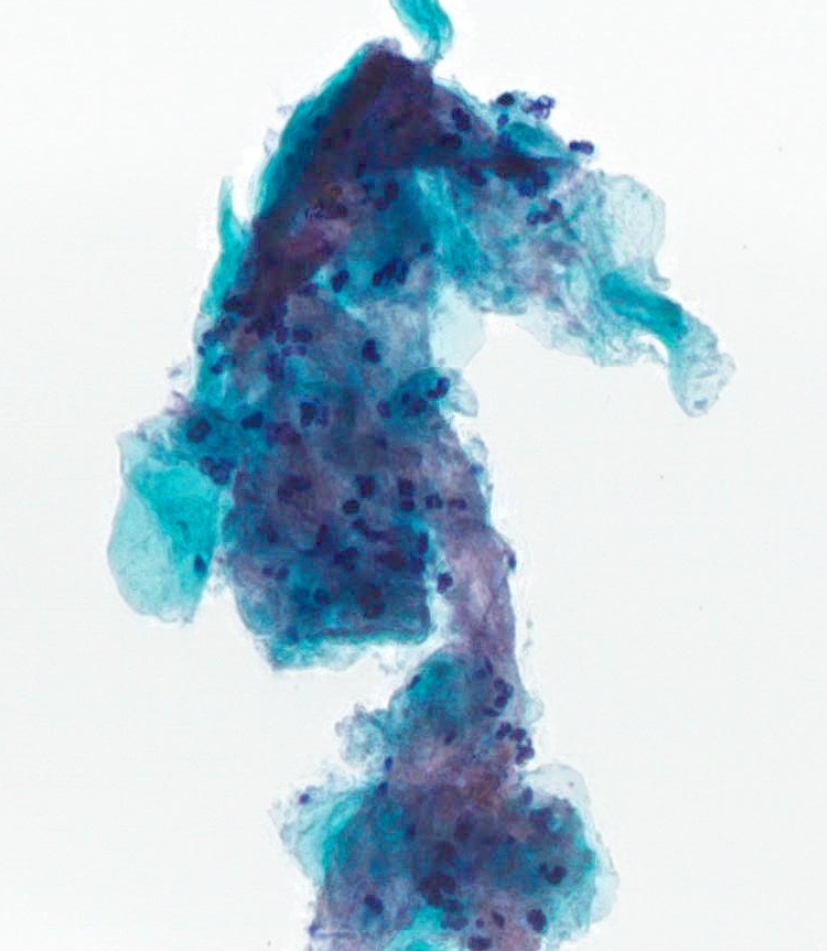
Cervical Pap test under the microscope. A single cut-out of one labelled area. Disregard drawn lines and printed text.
Finding: superficial squamous cell(s)
Category: normal cellular component